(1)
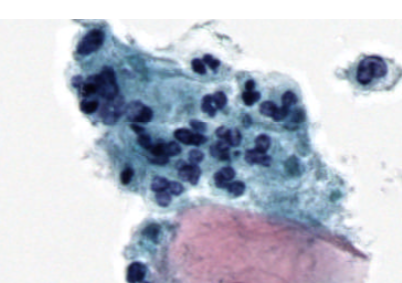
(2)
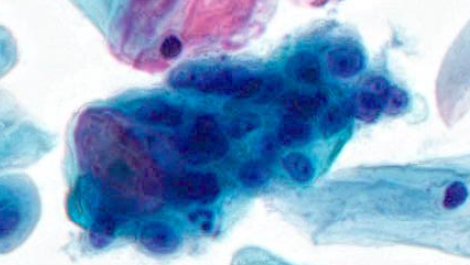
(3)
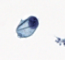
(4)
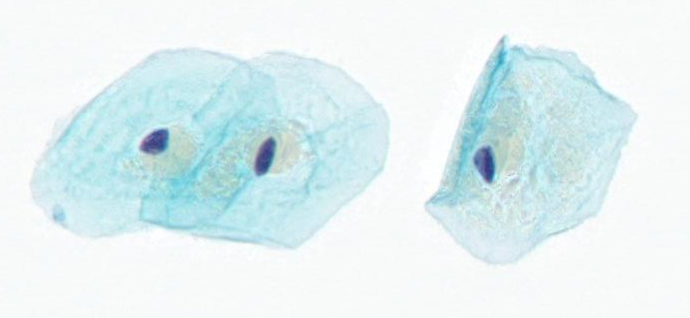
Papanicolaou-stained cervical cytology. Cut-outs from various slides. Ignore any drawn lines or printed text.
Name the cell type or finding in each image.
Image 1: neutrophil(s)
Image 2: squamous metaplasia
Image 3: atypical squamous cells of undetermined significance (ASC-US)
Image 4: intermediate squamous cell(s)